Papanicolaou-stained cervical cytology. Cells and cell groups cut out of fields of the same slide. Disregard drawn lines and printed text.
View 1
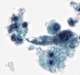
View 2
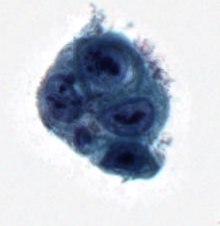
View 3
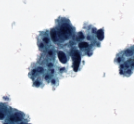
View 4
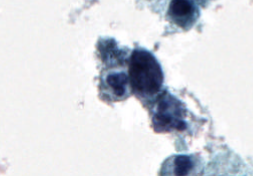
View 1: high-grade squamous intraepithelial lesion (HSIL)
View 2: high-grade squamous intraepithelial lesion (HSIL)
View 3: high-grade squamous intraepithelial lesion (HSIL)
View 4: high-grade squamous intraepithelial lesion (HSIL)